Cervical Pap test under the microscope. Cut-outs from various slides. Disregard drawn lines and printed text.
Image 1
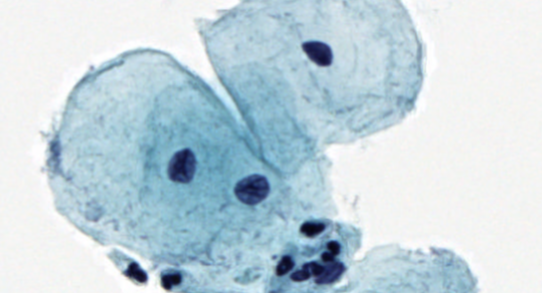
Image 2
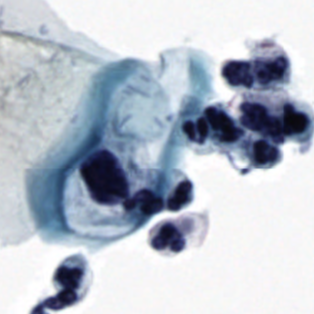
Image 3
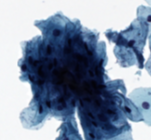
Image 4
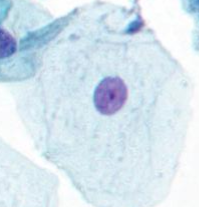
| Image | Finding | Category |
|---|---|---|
| 1 | intermediate squamous cell(s) | normal cellular component |
| 2 | LSIL | epithelial cell abnormality, squamous |
| 3 | intermediate squamous cell(s) | normal cellular component |
| 4 | intermediate squamous cell(s) | normal cellular component |